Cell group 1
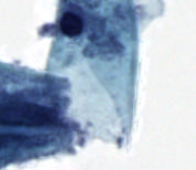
Cervical Pap test under the microscope.
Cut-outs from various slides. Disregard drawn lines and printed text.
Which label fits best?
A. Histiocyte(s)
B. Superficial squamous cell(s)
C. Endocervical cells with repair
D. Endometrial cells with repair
B. Superficial squamous cell(s)
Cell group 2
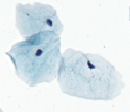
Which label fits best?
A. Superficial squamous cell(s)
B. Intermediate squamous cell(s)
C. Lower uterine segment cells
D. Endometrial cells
B. Intermediate squamous cell(s)